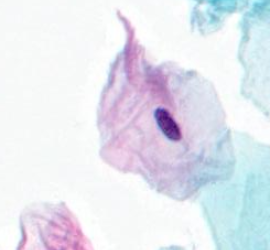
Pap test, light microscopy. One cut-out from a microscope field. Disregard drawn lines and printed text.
Superficial squamous cell(s). Category: normal cellular component.